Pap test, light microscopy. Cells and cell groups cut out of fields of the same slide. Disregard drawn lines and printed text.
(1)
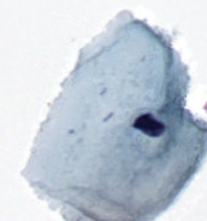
The finding here is superficial squamous cell(s).
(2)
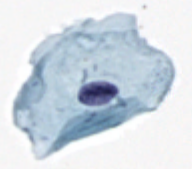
Read as intermediate squamous cell(s).